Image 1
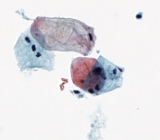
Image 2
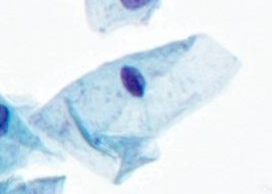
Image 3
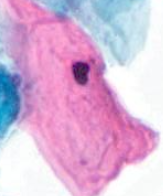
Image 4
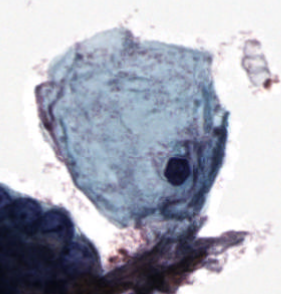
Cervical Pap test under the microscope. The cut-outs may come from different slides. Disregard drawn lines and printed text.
{"image_1": "keratotic change", "image_2": "ASC-US", "image_3": "superficial squamous cell(s)", "image_4": "intermediate squamous cell(s)"}